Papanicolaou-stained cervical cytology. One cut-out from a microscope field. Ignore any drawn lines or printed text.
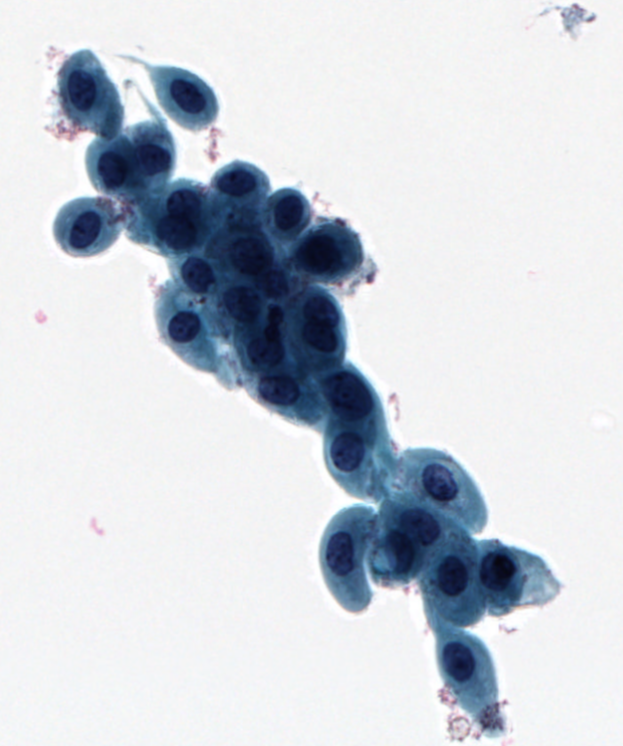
{"finding": "parabasal cell(s)", "category": "normal cellular component"}